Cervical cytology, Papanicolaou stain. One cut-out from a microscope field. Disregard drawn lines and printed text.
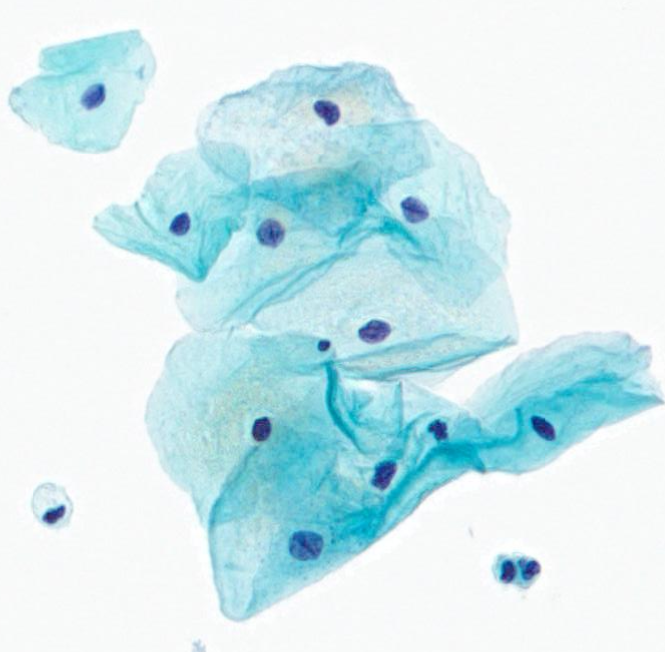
Finding: intermediate squamous cell(s)
Category: normal cellular component